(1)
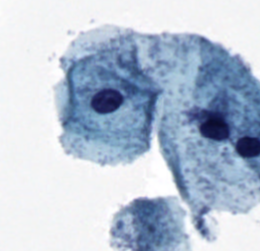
Pap test, light microscopy.
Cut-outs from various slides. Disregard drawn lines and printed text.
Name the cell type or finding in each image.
Seen here: intermediate squamous cell(s) (category: normal cellular component).
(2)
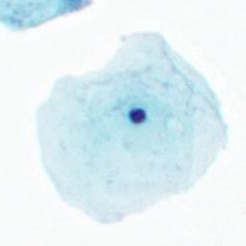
Superficial squamous cell(s). Category: normal cellular component.
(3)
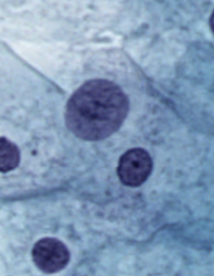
This shows atypical squamous cells of undetermined significance (ASC-US).